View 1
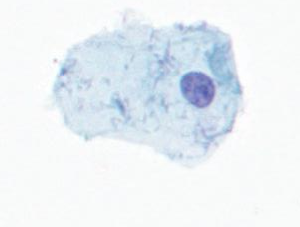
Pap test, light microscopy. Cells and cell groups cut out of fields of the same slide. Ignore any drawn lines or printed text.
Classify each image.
Interpretation: intermediate squamous cell(s).
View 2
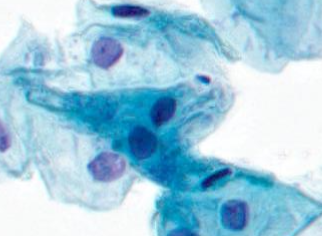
Read as intermediate squamous cell(s).
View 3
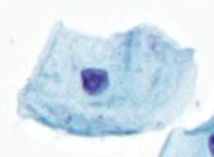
Read as intermediate squamous cell(s).
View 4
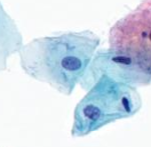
Seen here: intermediate squamous cell(s) (category: normal cellular component).
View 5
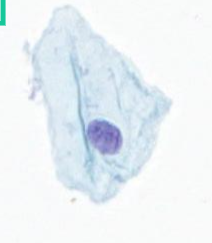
This shows intermediate squamous cell(s).
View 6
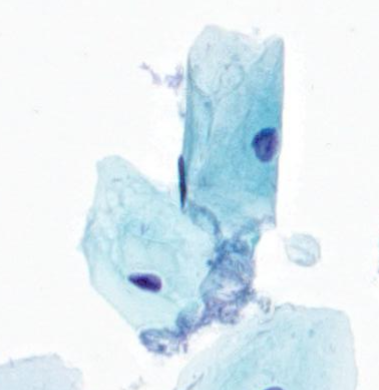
Intermediate squamous cell(s).
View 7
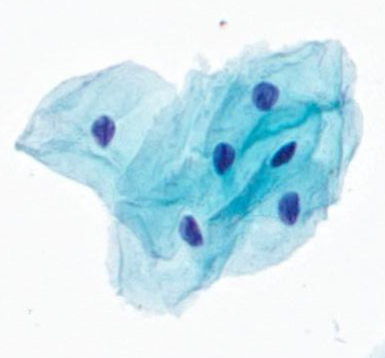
Seen here: intermediate squamous cell(s) (category: normal cellular component).
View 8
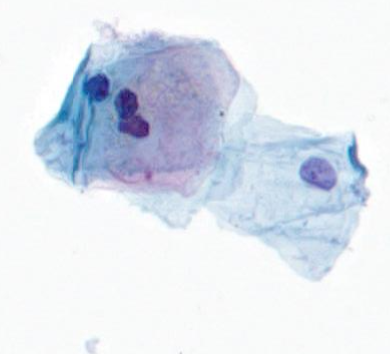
Intermediate squamous cell(s).